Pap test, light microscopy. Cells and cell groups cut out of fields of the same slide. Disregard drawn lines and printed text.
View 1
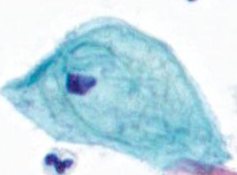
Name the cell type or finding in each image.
Intermediate squamous cell(s).
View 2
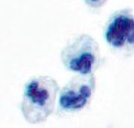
Polymorphonuclear neutrophil(s).
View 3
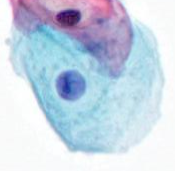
Interpretation: intermediate squamous cell(s).
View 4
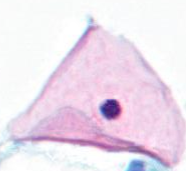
Superficial squamous cell(s).
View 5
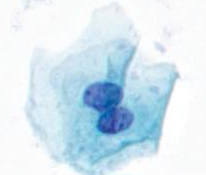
Interpretation: intermediate squamous cell(s).
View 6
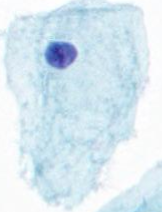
Read as intermediate squamous cell(s).